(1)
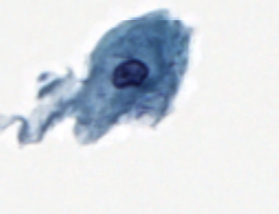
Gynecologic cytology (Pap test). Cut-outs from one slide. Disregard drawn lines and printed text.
Intermediate squamous cell(s). Category: normal cellular component.
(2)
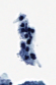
The finding here is neutrophil(s).
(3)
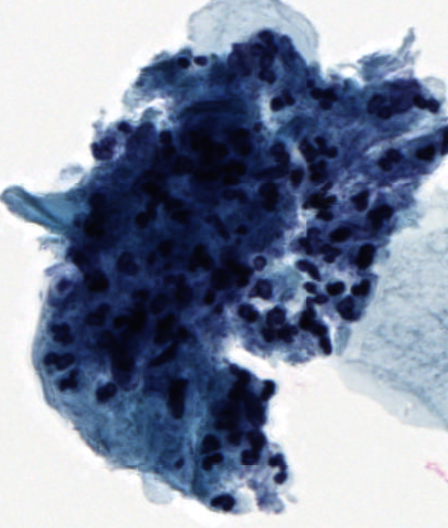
Read as neutrophil(s).